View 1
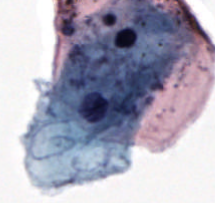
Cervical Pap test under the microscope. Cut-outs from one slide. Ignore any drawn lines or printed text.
Intermediate squamous cell(s).
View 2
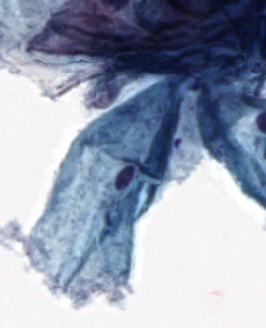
Intermediate squamous cell(s). Category: normal cellular component.
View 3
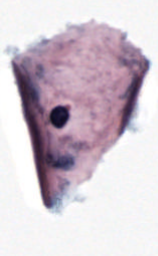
Seen here: superficial squamous cell(s) (category: normal cellular component).
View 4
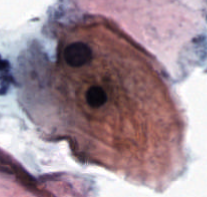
Superficial squamous cell(s). Category: normal cellular component.
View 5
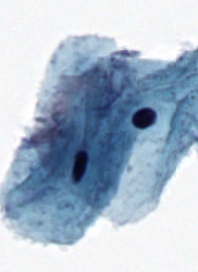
This shows superficial squamous cell(s).
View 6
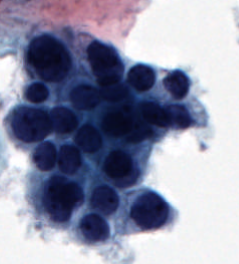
Read as endocervical cell(s).
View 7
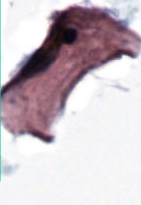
Superficial squamous cell(s).
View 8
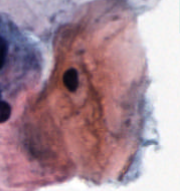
Interpretation: superficial squamous cell(s).